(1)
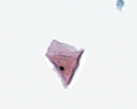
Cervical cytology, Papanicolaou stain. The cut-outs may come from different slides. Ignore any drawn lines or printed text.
{"finding": "superficial squamous cell(s)", "category": "normal cellular component"}
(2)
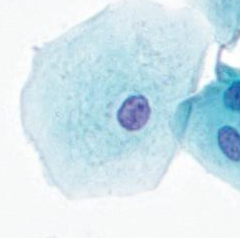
{"finding": "intermediate squamous cell(s)", "category": "normal cellular component"}
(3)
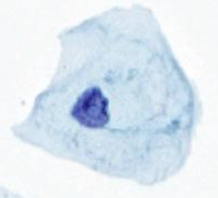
{"finding": "intermediate squamous cell(s)", "category": "normal cellular component"}
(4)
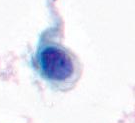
{"finding": "HSIL", "category": "epithelial cell abnormality, squamous"}
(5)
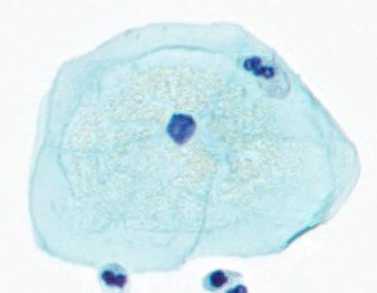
{"finding": "intermediate squamous cell(s)", "category": "normal cellular component"}